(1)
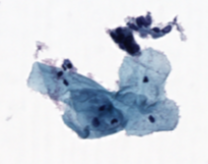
Cervical cytology, Papanicolaou stain.
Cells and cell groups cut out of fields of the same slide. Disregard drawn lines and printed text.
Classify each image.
Superficial squamous cell(s).
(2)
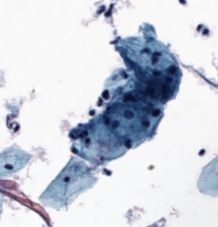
The finding here is intermediate squamous cell(s).
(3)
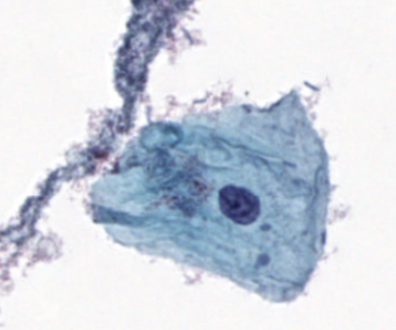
Read as intermediate squamous cell(s).
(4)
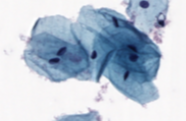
The finding here is intermediate squamous cell(s).